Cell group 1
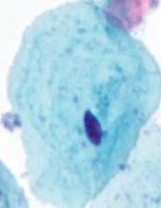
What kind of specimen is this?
Gynecologic cytology (Pap test).
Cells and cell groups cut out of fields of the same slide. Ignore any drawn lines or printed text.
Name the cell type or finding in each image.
Read as intermediate squamous cell(s).
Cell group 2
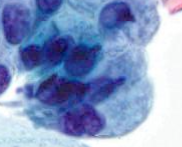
The finding here is endocervical glandular cell(s).
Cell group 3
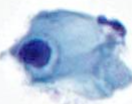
The finding here is atypical squamous cells of undetermined significance (ASC-US).